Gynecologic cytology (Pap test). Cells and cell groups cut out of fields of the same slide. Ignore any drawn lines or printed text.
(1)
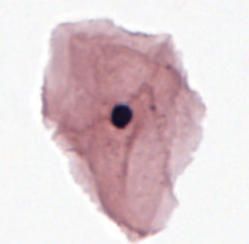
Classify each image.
Superficial squamous cell(s). Category: normal cellular component.
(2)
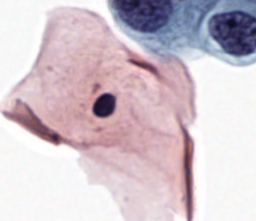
Superficial squamous cell(s). Category: normal cellular component.
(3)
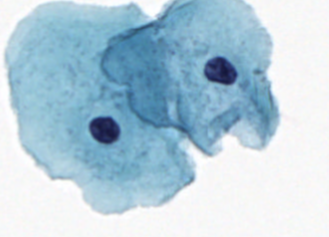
Seen here: intermediate squamous cell(s) (category: normal cellular component).
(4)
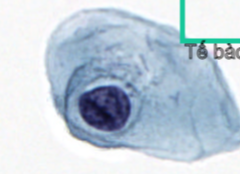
Read as ASC-US.
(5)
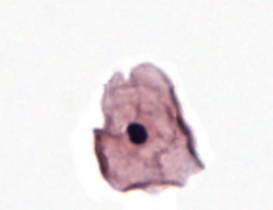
Superficial squamous cell(s). Category: normal cellular component.